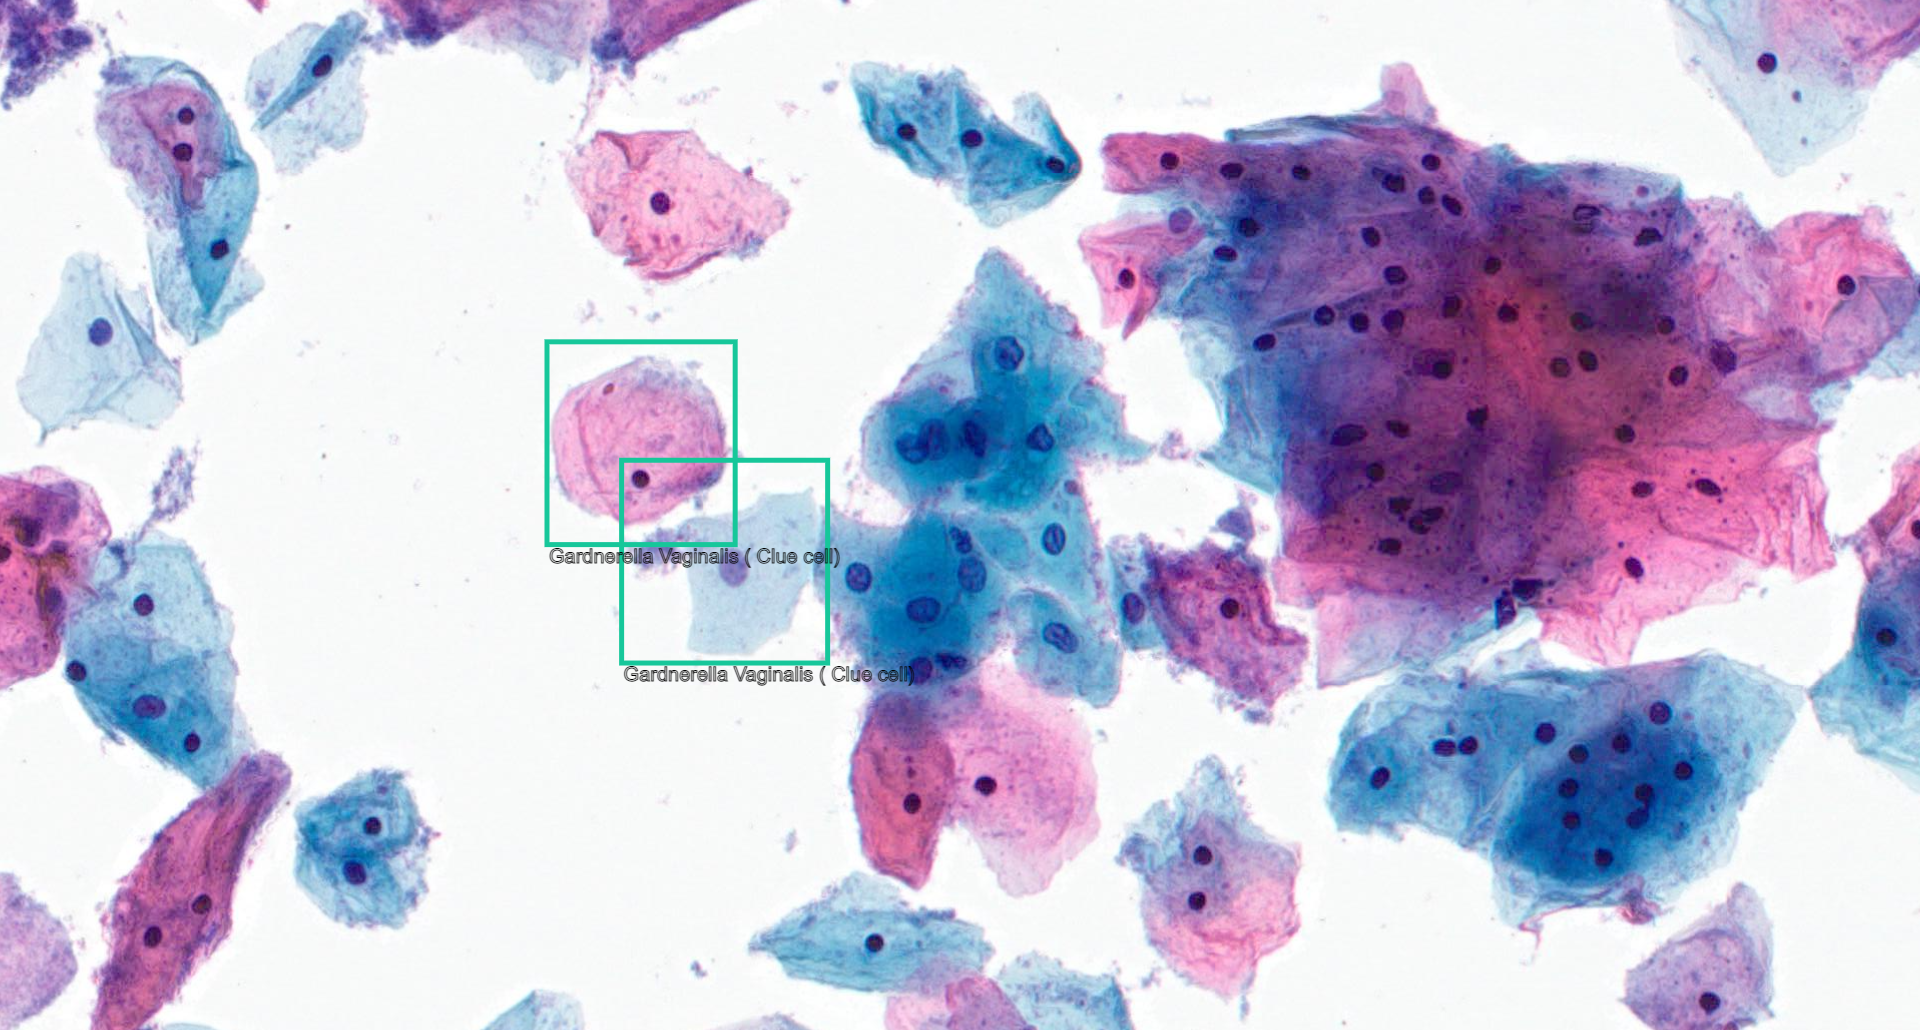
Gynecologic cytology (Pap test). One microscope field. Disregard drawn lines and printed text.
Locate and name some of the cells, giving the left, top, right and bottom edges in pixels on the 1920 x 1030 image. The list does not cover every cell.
Intermediate squamous cell(s) at left=7, top=235, right=201, bottom=459
Shift in flora suggestive of bacterial vaginosis at left=283, top=747, right=471, bottom=942
Superficial squamous cell(s) at left=537, top=118, right=813, bottom=306
Shift in flora suggestive of bacterial vaginosis at left=547, top=342, right=735, bottom=545
Shift in flora suggestive of bacterial vaginosis at left=622, top=460, right=828, bottom=663